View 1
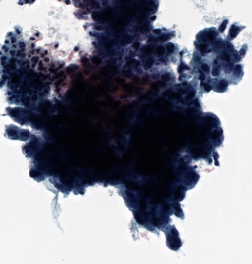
Gynecologic cytology (Pap test).
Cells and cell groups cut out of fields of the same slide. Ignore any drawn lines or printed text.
{"finding": "atypical glandular cells, favor neoplastic", "category": "epithelial cell abnormality, glandular"}
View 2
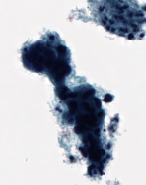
{"finding": "atypical glandular cells, favor neoplastic", "category": "epithelial cell abnormality, glandular"}